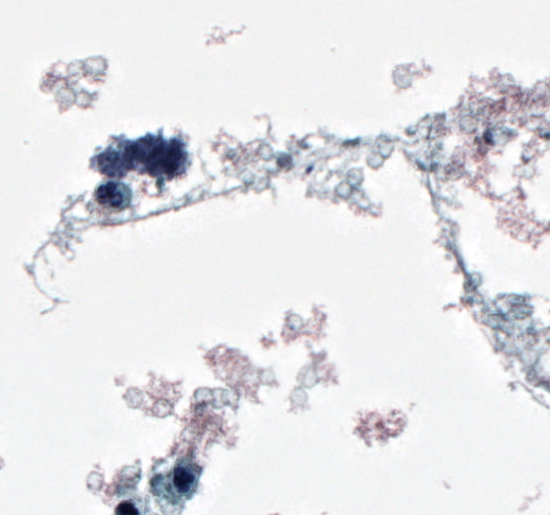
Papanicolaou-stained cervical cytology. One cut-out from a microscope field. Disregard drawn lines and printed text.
Finding: fungal organisms morphologically consistent with Candida spp.
Category: organism